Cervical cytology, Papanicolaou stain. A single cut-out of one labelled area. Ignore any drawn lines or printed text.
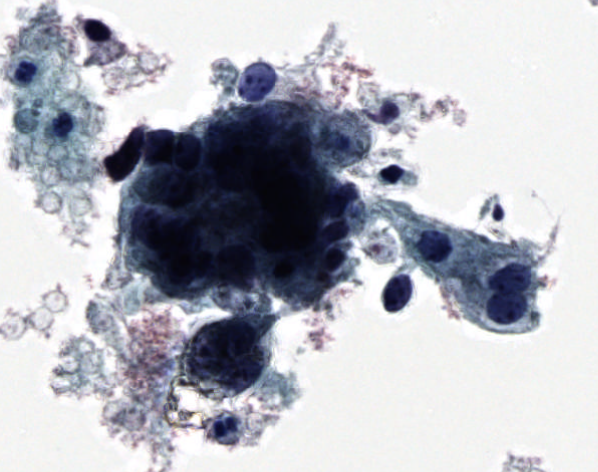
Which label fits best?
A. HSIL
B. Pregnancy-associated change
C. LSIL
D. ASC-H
A. HSIL